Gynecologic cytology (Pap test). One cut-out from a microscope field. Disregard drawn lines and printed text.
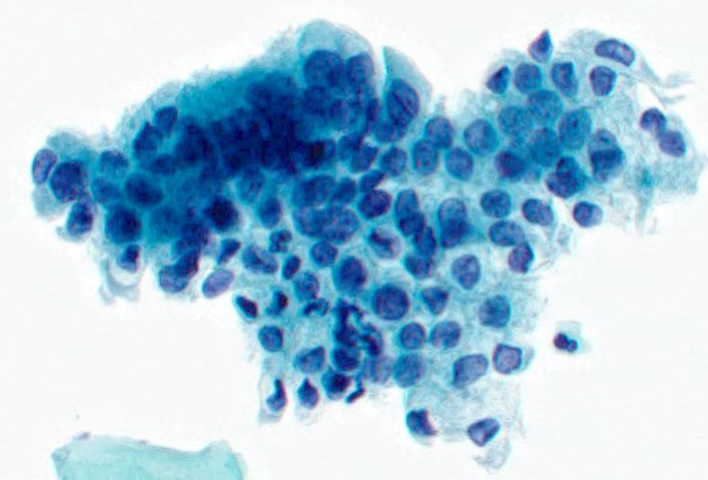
Finding: endocervical glandular cell(s)
Category: normal cellular component